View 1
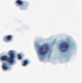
Papanicolaou-stained cervical cytology.
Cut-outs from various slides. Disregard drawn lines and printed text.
The finding here is intermediate squamous cell(s).
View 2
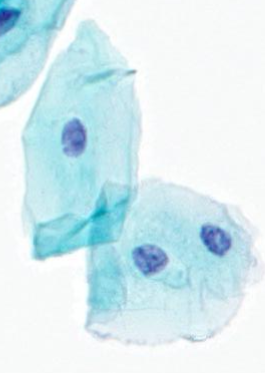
Read as intermediate squamous cell(s).